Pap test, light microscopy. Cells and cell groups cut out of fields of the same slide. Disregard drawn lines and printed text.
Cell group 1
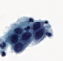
Read as high-grade squamous intraepithelial lesion (HSIL).
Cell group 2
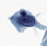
High-grade squamous intraepithelial lesion (HSIL).
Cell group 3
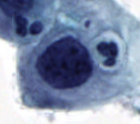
The finding here is high-grade squamous intraepithelial lesion (HSIL).
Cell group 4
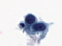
This shows high-grade squamous intraepithelial lesion (HSIL).